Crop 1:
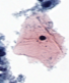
Gynecologic cytology (Pap test).
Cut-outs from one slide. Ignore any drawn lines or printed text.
{"finding": "superficial squamous cell(s)", "category": "normal cellular component"}
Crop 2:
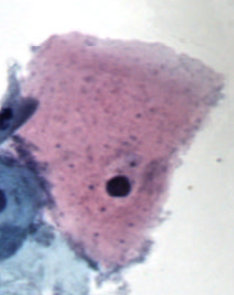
{"finding": "superficial squamous cell(s)", "category": "normal cellular component"}
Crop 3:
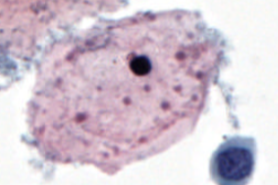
{"finding": "superficial squamous cell(s)", "category": "normal cellular component"}
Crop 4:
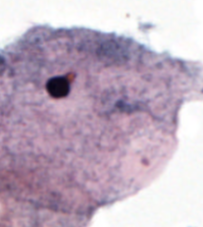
{"finding": "superficial squamous cell(s)", "category": "normal cellular component"}
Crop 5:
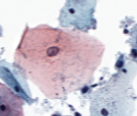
{"finding": "superficial squamous cell(s)", "category": "normal cellular component"}